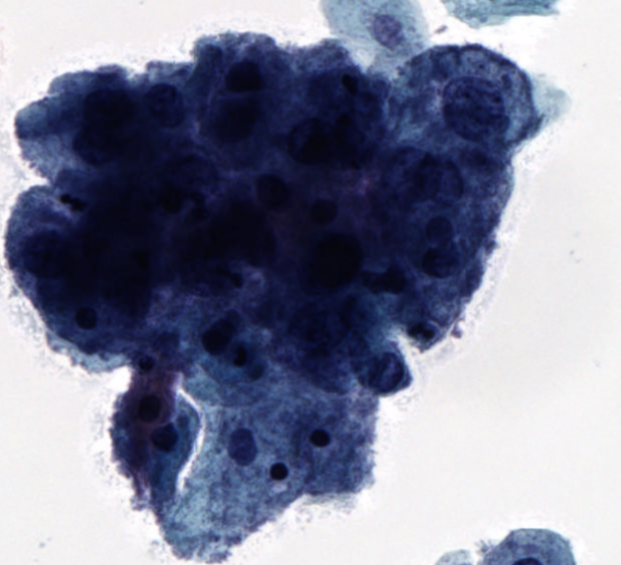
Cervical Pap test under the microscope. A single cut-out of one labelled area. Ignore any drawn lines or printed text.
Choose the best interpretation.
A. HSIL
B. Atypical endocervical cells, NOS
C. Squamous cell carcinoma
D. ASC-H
A. HSIL